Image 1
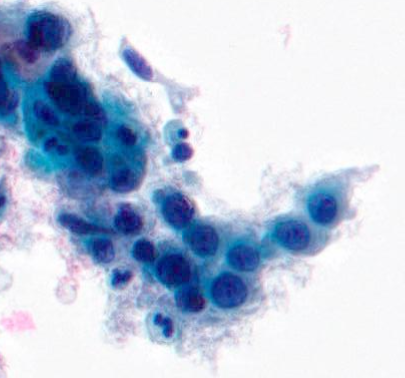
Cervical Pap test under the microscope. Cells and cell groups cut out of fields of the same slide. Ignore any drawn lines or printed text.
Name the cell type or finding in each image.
High-grade squamous intraepithelial lesion (HSIL).
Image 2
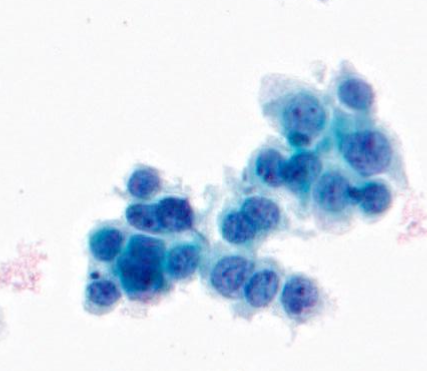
This shows high-grade squamous intraepithelial lesion (HSIL).
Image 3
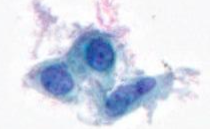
High-grade squamous intraepithelial lesion (HSIL). Category: epithelial cell abnormality, squamous.
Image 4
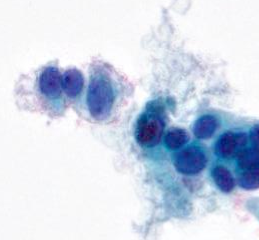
High-grade squamous intraepithelial lesion (HSIL).